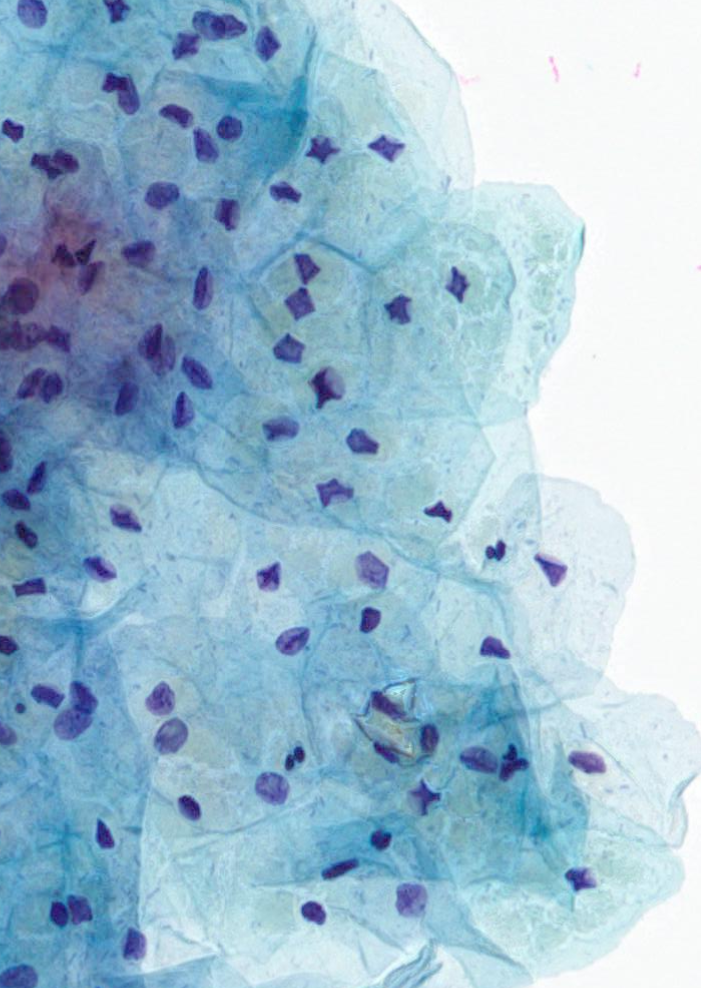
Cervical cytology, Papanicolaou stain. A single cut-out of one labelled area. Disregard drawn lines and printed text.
{"finding": "intermediate squamous cell(s)", "category": "normal cellular component"}